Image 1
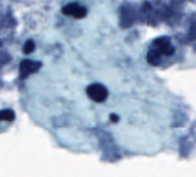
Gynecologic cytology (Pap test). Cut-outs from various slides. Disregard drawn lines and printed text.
Interpretation: superficial squamous cell(s).
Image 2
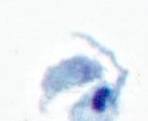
Read as Trichomonas vaginalis.
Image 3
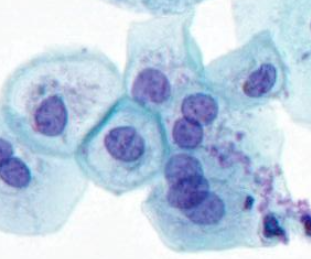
Atypical squamous cells, cannot exclude HSIL (ASC-H). Category: epithelial cell abnormality, squamous.